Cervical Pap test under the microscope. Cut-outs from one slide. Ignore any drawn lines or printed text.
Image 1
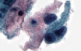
This shows high-grade squamous intraepithelial lesion (HSIL).
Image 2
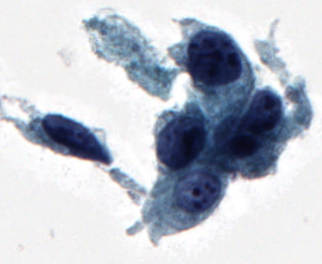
High-grade squamous intraepithelial lesion (HSIL). Category: epithelial cell abnormality, squamous.
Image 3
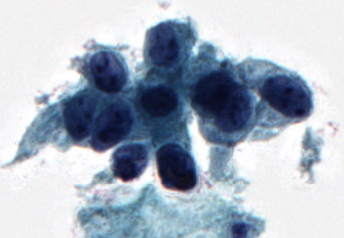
Seen here: high-grade squamous intraepithelial lesion (HSIL) (category: epithelial cell abnormality, squamous).
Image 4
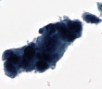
This shows high-grade squamous intraepithelial lesion (HSIL).
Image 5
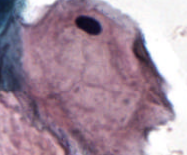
This shows superficial squamous cell(s).
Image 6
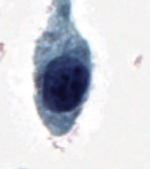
This shows high-grade squamous intraepithelial lesion (HSIL).